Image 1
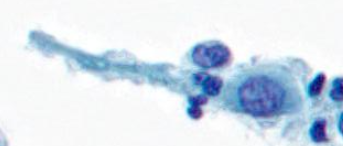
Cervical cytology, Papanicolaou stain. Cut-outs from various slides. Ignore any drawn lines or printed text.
Finding: squamous metaplasia
Category: non-neoplastic finding
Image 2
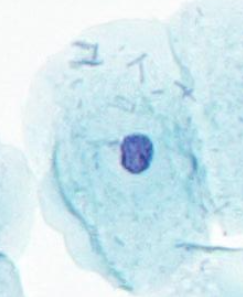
Finding: superficial squamous cell(s)
Category: normal cellular component
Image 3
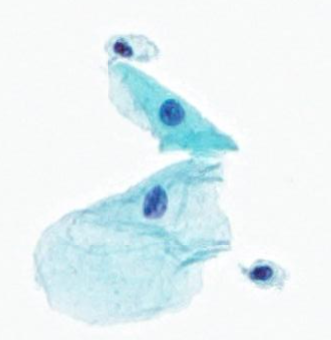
Finding: intermediate squamous cell(s)
Category: normal cellular component
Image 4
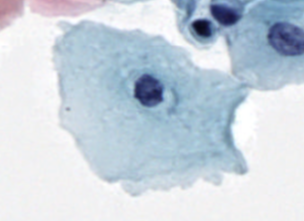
Finding: intermediate squamous cell(s)
Category: normal cellular component
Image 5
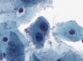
Finding: parabasal cell(s)
Category: normal cellular component